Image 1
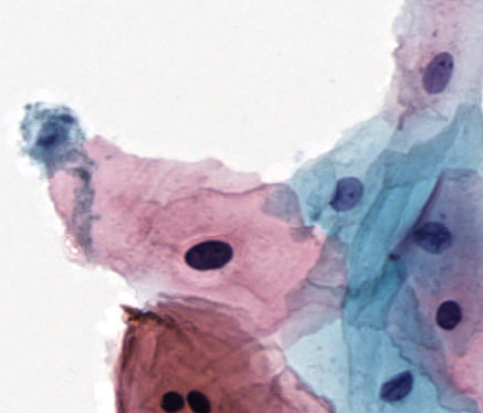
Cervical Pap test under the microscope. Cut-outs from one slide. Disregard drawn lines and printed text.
Superficial squamous cell(s). Category: normal cellular component.
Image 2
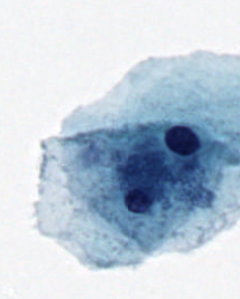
The finding here is Gardnerella vaginalis (shift in flora suggestive of bacterial vaginosis).
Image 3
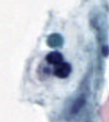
This shows neutrophil(s).